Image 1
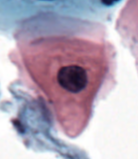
Cervical cytology, Papanicolaou stain.
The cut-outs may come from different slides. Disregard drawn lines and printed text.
Read as superficial squamous cell(s).
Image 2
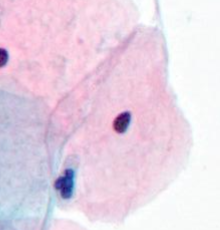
Interpretation: superficial squamous cell(s).
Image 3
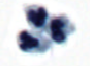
Read as neutrophil(s).
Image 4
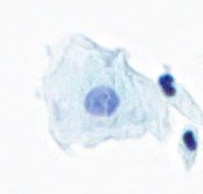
Seen here: intermediate squamous cell(s) (category: normal cellular component).
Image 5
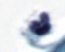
The finding here is neutrophil(s).